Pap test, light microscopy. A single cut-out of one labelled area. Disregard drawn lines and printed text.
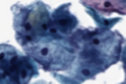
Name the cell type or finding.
The finding here is shift in flora suggestive of bacterial vaginosis.